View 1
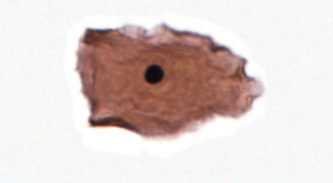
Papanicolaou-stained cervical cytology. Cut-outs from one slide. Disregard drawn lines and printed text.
Interpretation: superficial squamous cell(s).
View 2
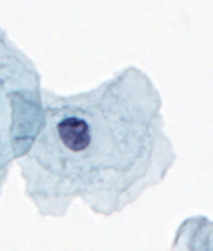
Read as superficial squamous cell(s).
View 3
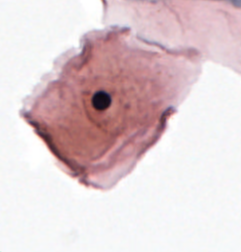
Superficial squamous cell(s).
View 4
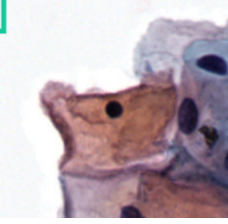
Superficial squamous cell(s).
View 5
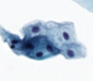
Interpretation: atypical squamous cells of undetermined significance (ASC-US).
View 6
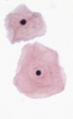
This shows superficial squamous cell(s).